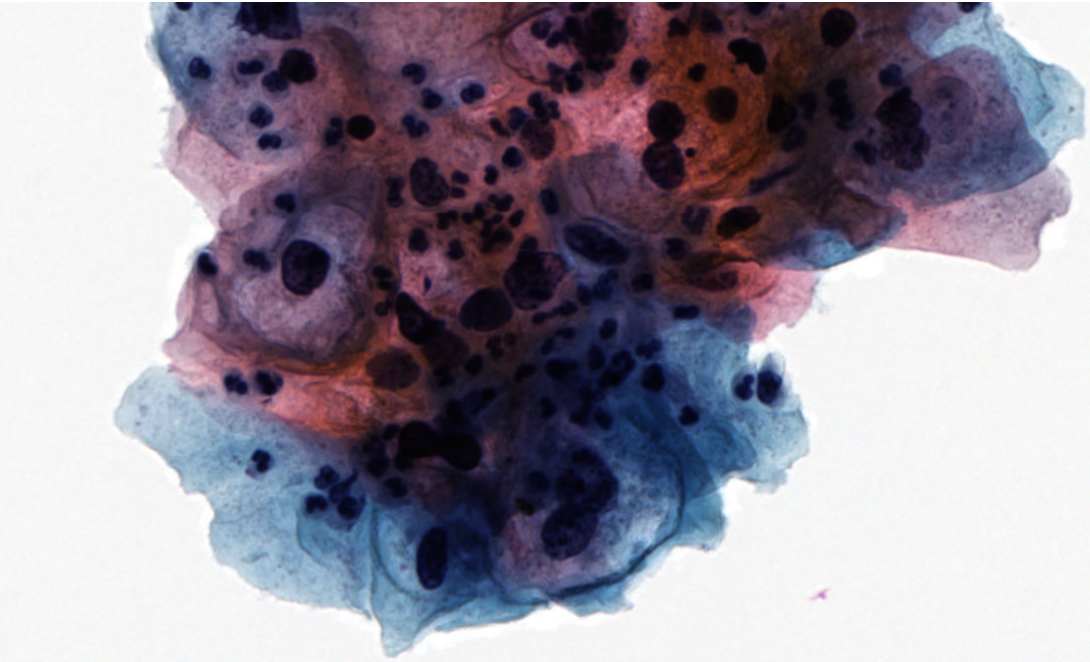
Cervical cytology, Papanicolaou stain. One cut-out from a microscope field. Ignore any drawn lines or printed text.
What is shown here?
Interpretation: low-grade squamous intraepithelial lesion (LSIL).